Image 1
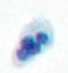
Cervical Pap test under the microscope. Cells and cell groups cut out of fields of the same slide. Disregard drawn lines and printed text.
The finding here is polymorphonuclear neutrophil(s).
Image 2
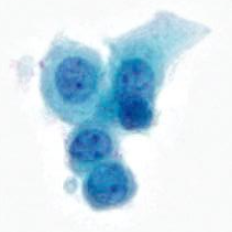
Basal cell(s). Category: normal cellular component.
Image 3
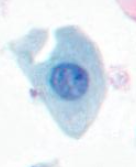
Seen here: intermediate squamous cell(s) (category: normal cellular component).
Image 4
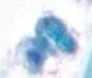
Interpretation: Trichomonas vaginalis.
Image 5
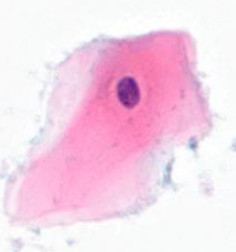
Read as superficial squamous cell(s).
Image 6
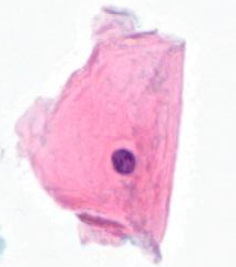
Seen here: superficial squamous cell(s) (category: normal cellular component).
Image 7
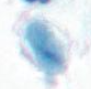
This shows Trichomonas vaginalis.
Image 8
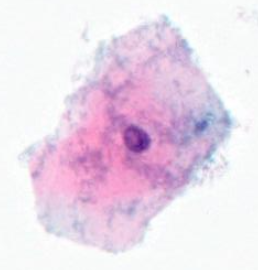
Superficial squamous cell(s).